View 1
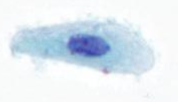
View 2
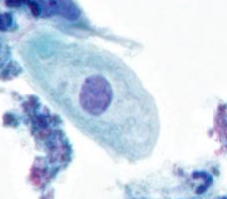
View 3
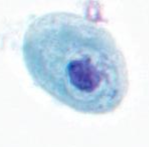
Pap test, light microscopy.
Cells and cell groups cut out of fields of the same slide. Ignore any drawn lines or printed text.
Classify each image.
View 1: atypical squamous cells, cannot exclude HSIL (ASC-H)
View 2: intermediate squamous cell(s)
View 3: ASC-US